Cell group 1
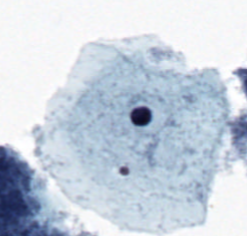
Pap test, light microscopy.
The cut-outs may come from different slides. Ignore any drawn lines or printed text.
This shows superficial squamous cell(s).
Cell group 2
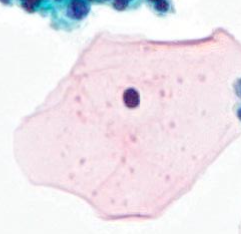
Superficial squamous cell(s). Category: normal cellular component.
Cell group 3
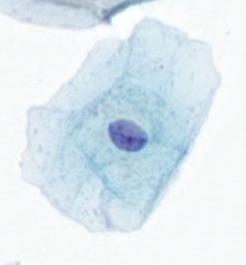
The finding here is intermediate squamous cell(s).
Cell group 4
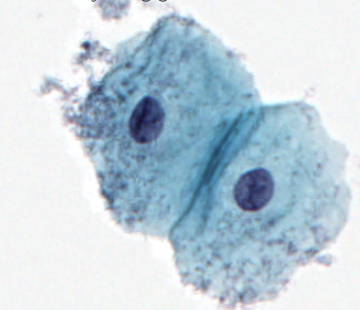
Interpretation: intermediate squamous cell(s).
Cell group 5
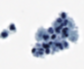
The finding here is Trichomonas vaginalis.
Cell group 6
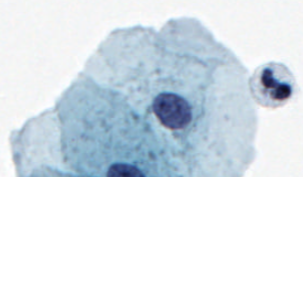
Interpretation: intermediate squamous cell(s).
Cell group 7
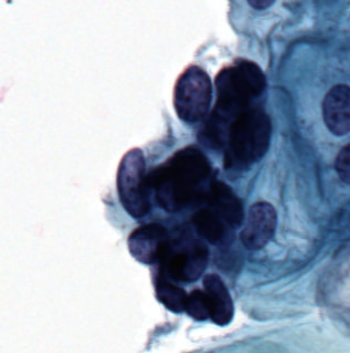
The finding here is adenocarcinoma, not otherwise specified.
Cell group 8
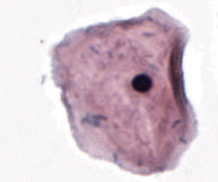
Superficial squamous cell(s). Category: normal cellular component.